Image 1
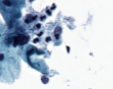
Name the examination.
Cervical Pap test under the microscope.
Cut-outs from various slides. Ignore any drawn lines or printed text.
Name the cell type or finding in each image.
Read as neutrophil(s).
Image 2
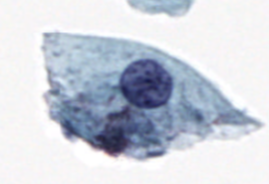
Interpretation: atypical squamous cells of undetermined significance (ASC-US).
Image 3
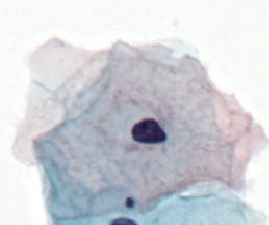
The finding here is intermediate squamous cell(s).
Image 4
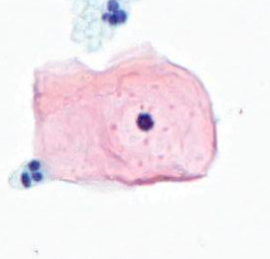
Superficial squamous cell(s).
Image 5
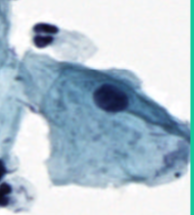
Seen here: intermediate squamous cell(s) (category: normal cellular component).